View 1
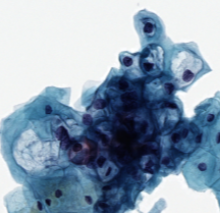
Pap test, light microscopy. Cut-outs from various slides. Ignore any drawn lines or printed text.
Read as LSIL.
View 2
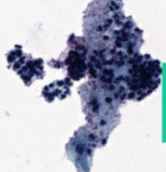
The finding here is Gardnerella vaginalis (shift in flora suggestive of bacterial vaginosis).
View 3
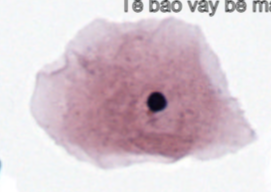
This shows superficial squamous cell(s).
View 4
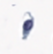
Interpretation: endocervical cell(s).
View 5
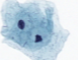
Intermediate squamous cell(s). Category: normal cellular component.
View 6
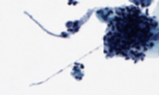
Fungal organisms morphologically consistent with Candida spp.
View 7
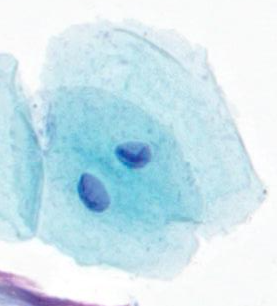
Seen here: intermediate squamous cell(s) (category: normal cellular component).
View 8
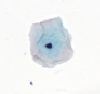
Superficial squamous cell(s). Category: normal cellular component.